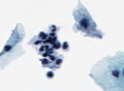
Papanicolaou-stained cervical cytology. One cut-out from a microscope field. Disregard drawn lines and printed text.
{"finding": "neutrophil(s)"}